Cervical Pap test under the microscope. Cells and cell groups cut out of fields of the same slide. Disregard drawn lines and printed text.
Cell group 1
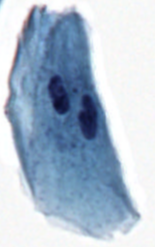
{"finding": "intermediate squamous cell(s)", "category": "normal cellular component"}
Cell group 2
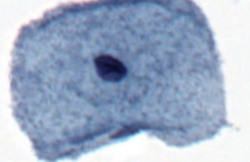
{"finding": "superficial squamous cell(s)", "category": "normal cellular component"}
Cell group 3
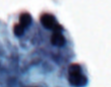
{"finding": "neutrophil(s)"}